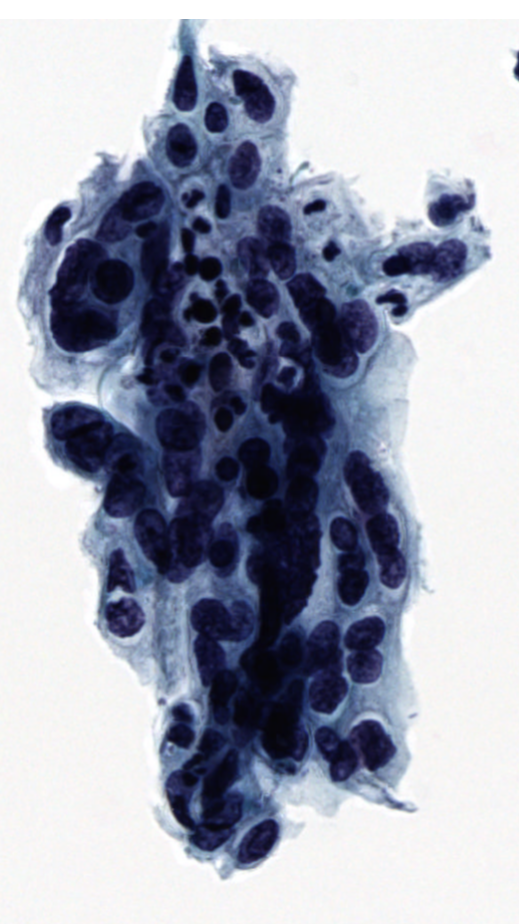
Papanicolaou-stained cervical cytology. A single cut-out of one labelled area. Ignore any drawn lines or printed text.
High-grade squamous intraepithelial lesion (HSIL). Category: epithelial cell abnormality, squamous.